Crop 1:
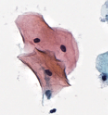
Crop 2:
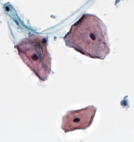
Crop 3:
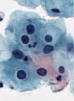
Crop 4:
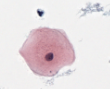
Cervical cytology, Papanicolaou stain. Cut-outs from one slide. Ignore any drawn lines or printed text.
Crop 1: superficial squamous cell(s)
Crop 2: superficial squamous cell(s)
Crop 3: ASC-US
Crop 4: superficial squamous cell(s)